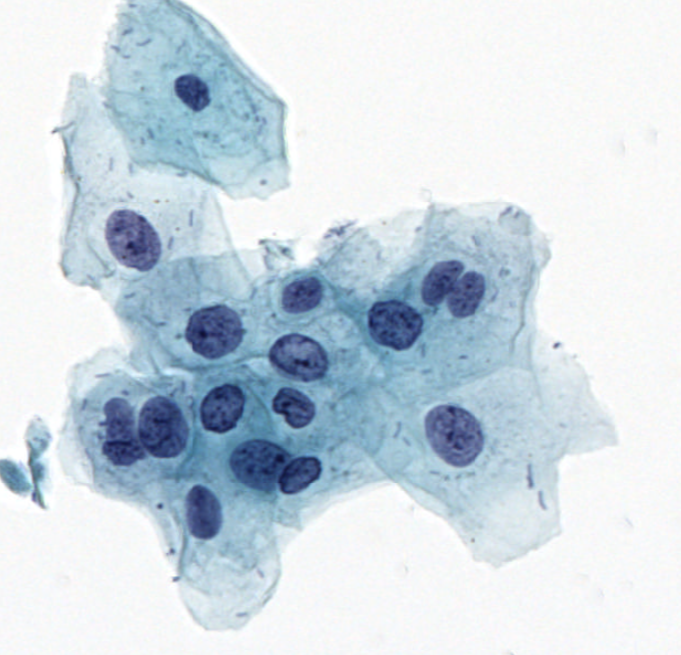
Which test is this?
Cervical Pap test under the microscope.
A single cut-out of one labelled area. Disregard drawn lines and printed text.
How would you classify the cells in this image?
The finding here is LSIL.